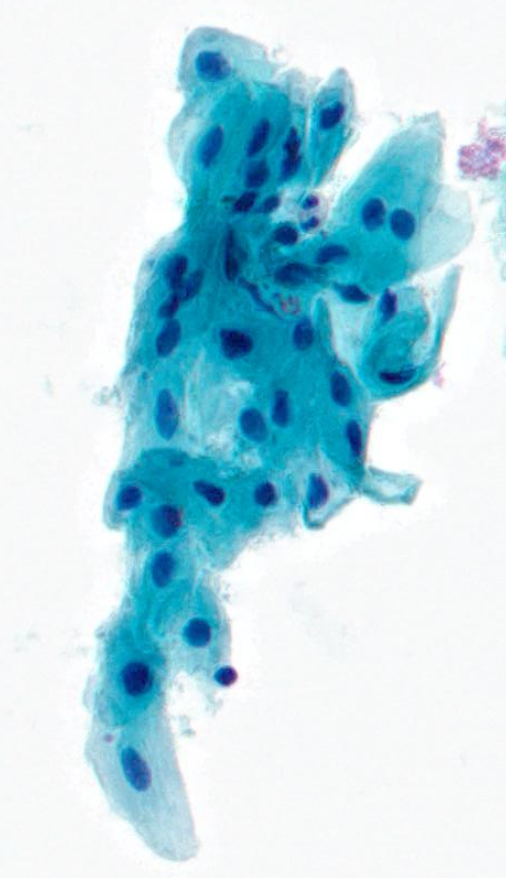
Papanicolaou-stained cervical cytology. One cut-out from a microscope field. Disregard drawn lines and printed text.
Squamous metaplasia. Category: non-neoplastic finding.